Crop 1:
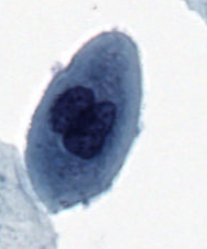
Pap test, light microscopy.
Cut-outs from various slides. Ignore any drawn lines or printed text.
{"finding": "ASC-H", "category": "epithelial cell abnormality, squamous"}
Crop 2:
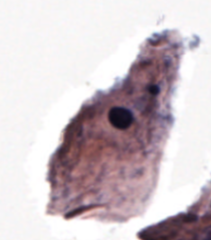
{"finding": "superficial squamous cell(s)", "category": "normal cellular component"}
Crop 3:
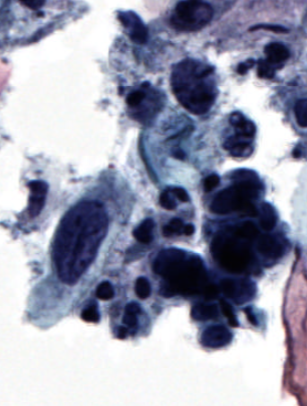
{"finding": "HSIL", "category": "epithelial cell abnormality, squamous"}
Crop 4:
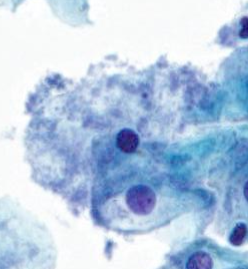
{"finding": "Gardnerella vaginalis", "category": "organism"}
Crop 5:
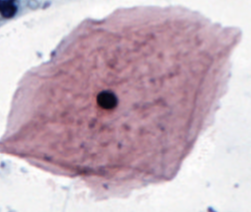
{"finding": "superficial squamous cell(s)", "category": "normal cellular component"}
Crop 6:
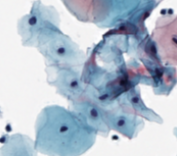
{"finding": "intermediate squamous cell(s)", "category": "normal cellular component"}